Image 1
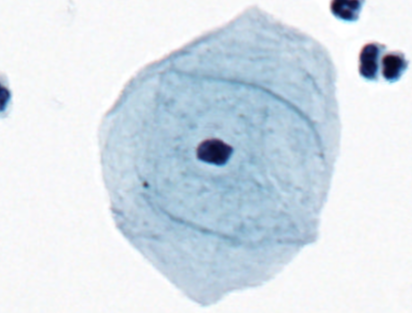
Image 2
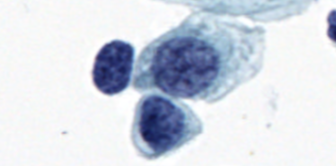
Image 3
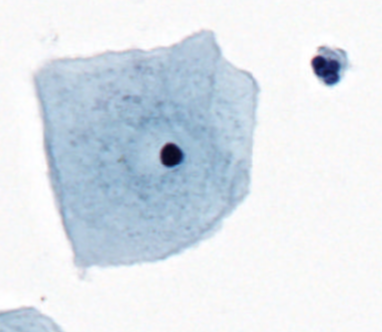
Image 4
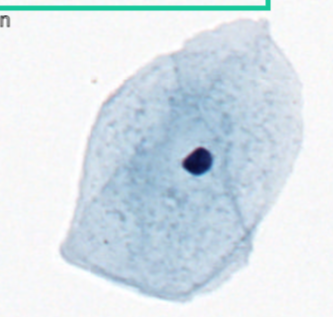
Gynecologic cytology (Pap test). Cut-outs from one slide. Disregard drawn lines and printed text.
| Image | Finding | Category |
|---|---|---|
| 1 | superficial squamous cell(s) | normal cellular component |
| 2 | HSIL | epithelial cell abnormality, squamous |
| 3 | superficial squamous cell(s) | normal cellular component |
| 4 | superficial squamous cell(s) | normal cellular component |